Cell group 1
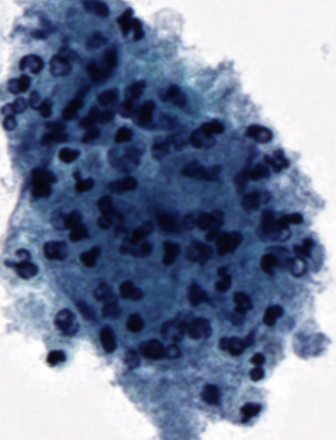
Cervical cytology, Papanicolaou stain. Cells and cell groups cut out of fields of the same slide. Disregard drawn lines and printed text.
{"finding": "neutrophil(s)"}
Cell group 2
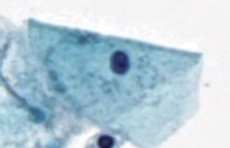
{"finding": "superficial squamous cell(s)", "category": "normal cellular component"}
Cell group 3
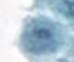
{"finding": "Trichomonas vaginalis", "category": "organism"}
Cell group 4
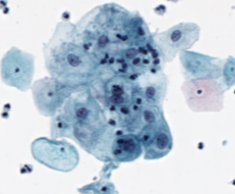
{"finding": "intermediate squamous cell(s)", "category": "normal cellular component"}
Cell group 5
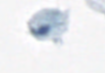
{"finding": "Trichomonas vaginalis", "category": "organism"}
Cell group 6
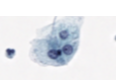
{"finding": "intermediate squamous cell(s)", "category": "normal cellular component"}
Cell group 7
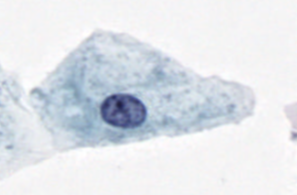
{"finding": "intermediate squamous cell(s)", "category": "normal cellular component"}
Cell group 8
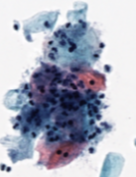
{"finding": "neutrophil(s)"}